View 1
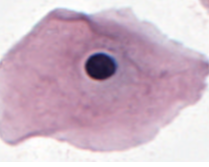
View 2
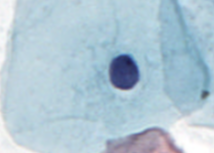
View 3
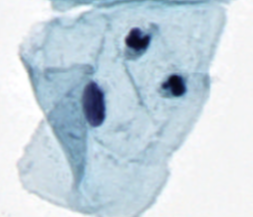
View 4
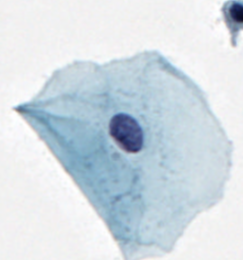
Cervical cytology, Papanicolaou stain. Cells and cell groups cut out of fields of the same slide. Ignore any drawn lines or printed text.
View 1: superficial squamous cell(s)
View 2: intermediate squamous cell(s)
View 3: intermediate squamous cell(s)
View 4: intermediate squamous cell(s)